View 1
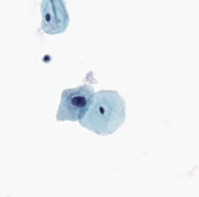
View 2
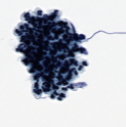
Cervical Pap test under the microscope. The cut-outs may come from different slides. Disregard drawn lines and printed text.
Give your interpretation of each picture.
View 1: LSIL
View 2: polymorphonuclear neutrophil(s)